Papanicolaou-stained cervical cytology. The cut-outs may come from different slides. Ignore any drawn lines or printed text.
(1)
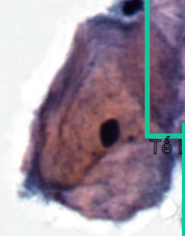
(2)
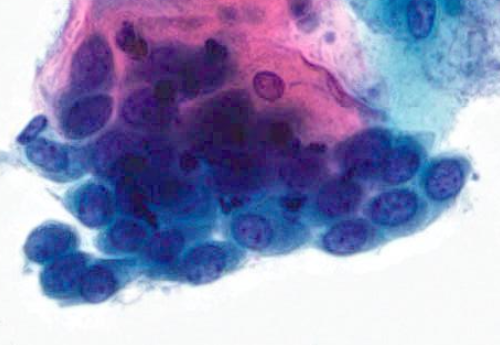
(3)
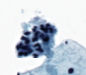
Image 1: superficial squamous cell(s)
Image 2: endocervical cell(s)
Image 3: polymorphonuclear neutrophil(s)